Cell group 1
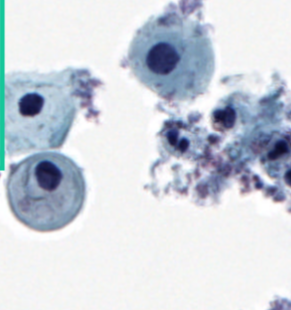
Cervical cytology, Papanicolaou stain.
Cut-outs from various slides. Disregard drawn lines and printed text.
Seen here: parabasal cell(s) (category: normal cellular component).
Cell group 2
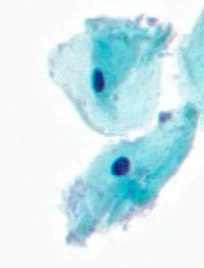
Superficial squamous cell(s).
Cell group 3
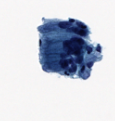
Endocervical glandular cell(s). Category: normal cellular component.
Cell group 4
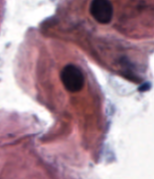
The finding here is superficial squamous cell(s).
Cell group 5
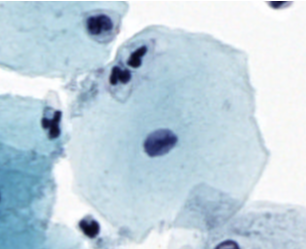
Interpretation: intermediate squamous cell(s).
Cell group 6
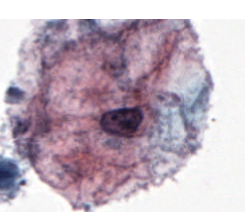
This shows superficial squamous cell(s).